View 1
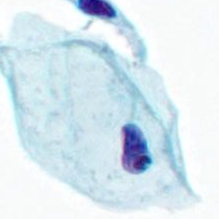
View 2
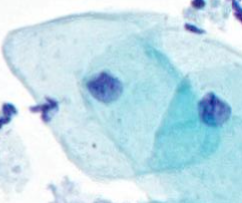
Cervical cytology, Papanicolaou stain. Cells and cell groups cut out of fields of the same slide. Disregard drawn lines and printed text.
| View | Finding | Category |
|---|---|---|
| 1 | intermediate squamous cell(s) | normal cellular component |
| 2 | intermediate squamous cell(s) | normal cellular component |